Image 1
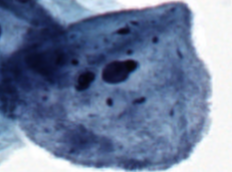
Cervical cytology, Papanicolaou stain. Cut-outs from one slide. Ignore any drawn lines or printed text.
{"finding": "Gardnerella vaginalis", "category": "organism"}
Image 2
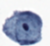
{"finding": "Gardnerella vaginalis", "category": "organism"}
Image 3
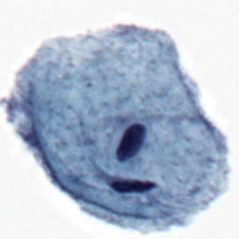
{"finding": "superficial squamous cell(s)", "category": "normal cellular component"}
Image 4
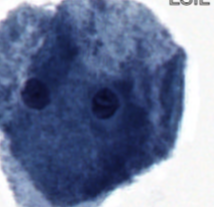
{"finding": "Gardnerella vaginalis", "category": "organism"}